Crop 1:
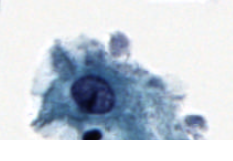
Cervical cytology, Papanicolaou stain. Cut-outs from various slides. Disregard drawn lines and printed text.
The finding here is Gardnerella vaginalis (shift in flora suggestive of bacterial vaginosis).
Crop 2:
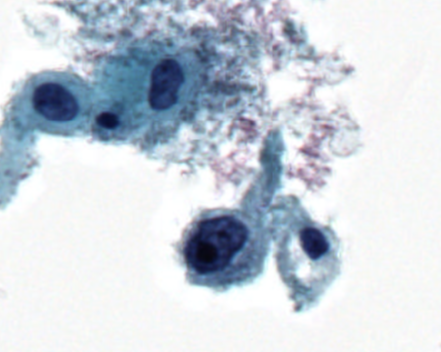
Read as atypical endocervical cells, not otherwise specified.
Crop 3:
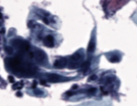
Interpretation: squamous metaplasia.